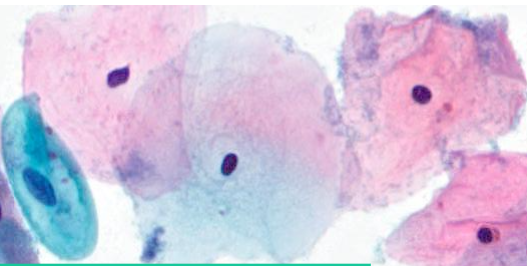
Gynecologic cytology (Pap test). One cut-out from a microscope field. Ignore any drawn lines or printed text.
{"finding": "superficial squamous cell(s)", "category": "normal cellular component"}